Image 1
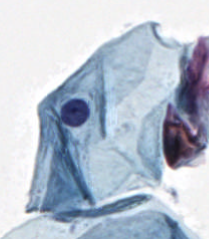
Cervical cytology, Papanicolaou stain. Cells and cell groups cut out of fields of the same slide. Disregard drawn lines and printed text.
{"finding": "intermediate squamous cell(s)", "category": "normal cellular component"}
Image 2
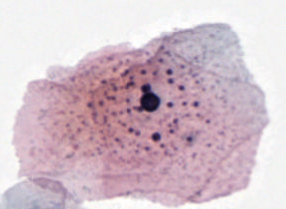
{"finding": "superficial squamous cell(s)", "category": "normal cellular component"}
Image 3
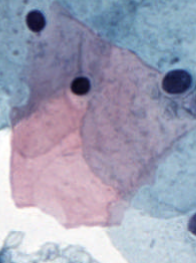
{"finding": "superficial squamous cell(s)", "category": "normal cellular component"}
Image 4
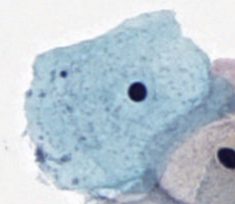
{"finding": "superficial squamous cell(s)", "category": "normal cellular component"}